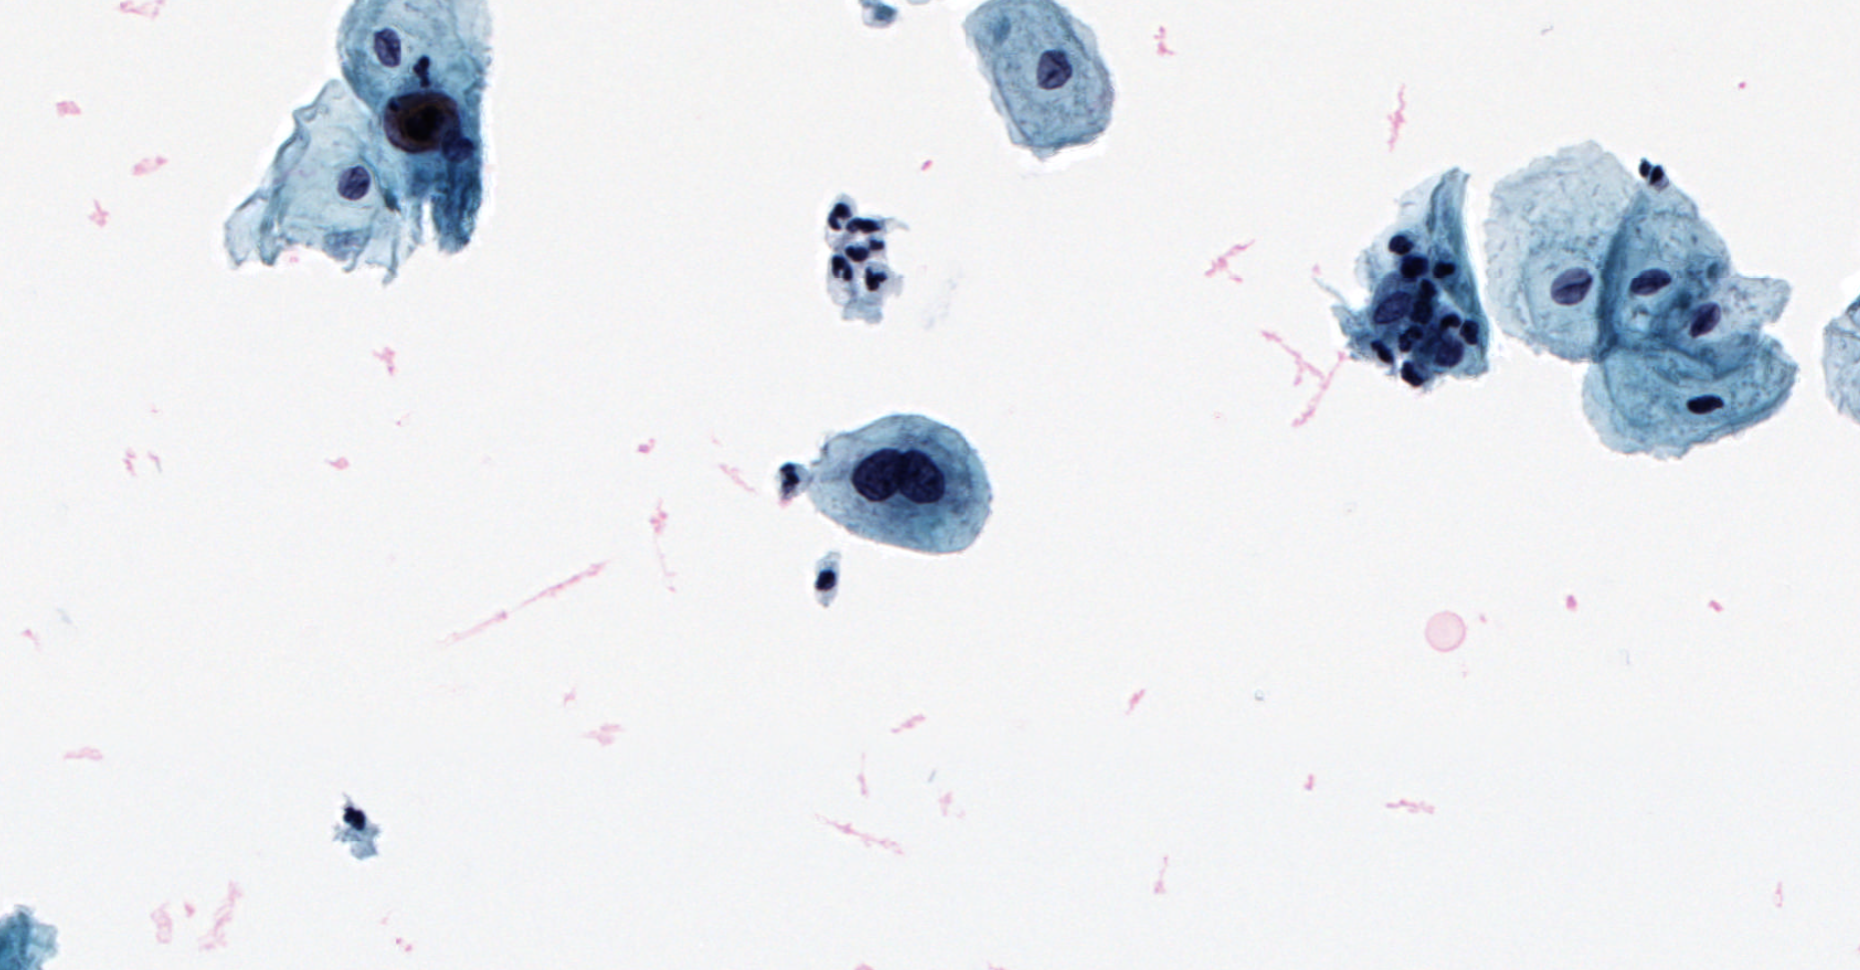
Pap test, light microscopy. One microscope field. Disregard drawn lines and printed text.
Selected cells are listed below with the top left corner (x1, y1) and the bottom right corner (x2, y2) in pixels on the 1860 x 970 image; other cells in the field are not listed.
ASC-H at x1=359, y1=61, x2=486, y2=175
ASC-H at x1=791, y1=390, x2=1034, y2=624
Intermediate squamous cell(s) at x1=1410, y1=71, x2=1860, y2=482